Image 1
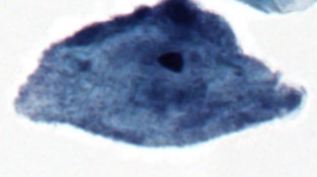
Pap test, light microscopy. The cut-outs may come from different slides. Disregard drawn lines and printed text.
The finding here is superficial squamous cell(s).
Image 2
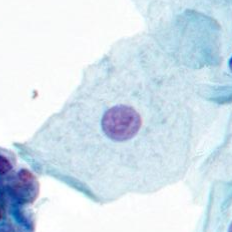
The finding here is intermediate squamous cell(s).
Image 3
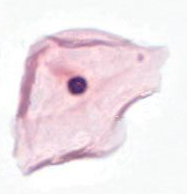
Interpretation: superficial squamous cell(s).
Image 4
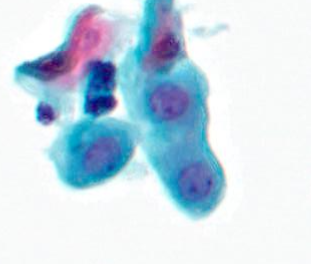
Squamous metaplasia.
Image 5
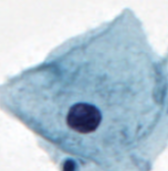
Interpretation: intermediate squamous cell(s).
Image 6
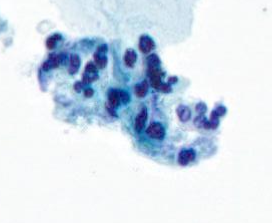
Polymorphonuclear neutrophil(s).
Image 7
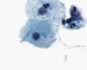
Squamous metaplasia.
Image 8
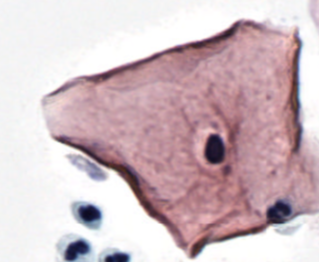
Interpretation: superficial squamous cell(s).